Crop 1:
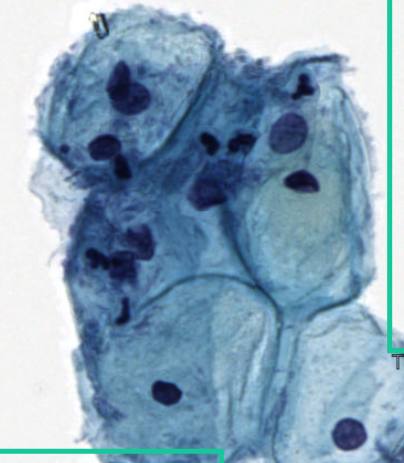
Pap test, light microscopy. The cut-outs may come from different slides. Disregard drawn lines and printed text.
Interpretation: intermediate squamous cell(s).
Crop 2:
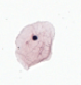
The finding here is superficial squamous cell(s).